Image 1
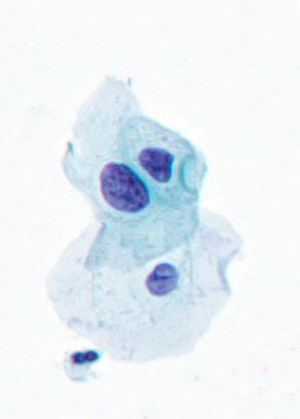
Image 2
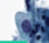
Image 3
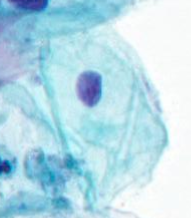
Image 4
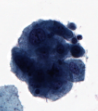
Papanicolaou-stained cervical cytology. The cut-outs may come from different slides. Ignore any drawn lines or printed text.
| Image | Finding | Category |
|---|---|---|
| 1 | LSIL | epithelial cell abnormality, squamous |
| 2 | atypical squamous cells, cannot exclude HSIL (ASC-H) | epithelial cell abnormality, squamous |
| 3 | intermediate squamous cell(s) | normal cellular component |
| 4 | atypical squamous cells, cannot exclude HSIL (ASC-H) | epithelial cell abnormality, squamous |